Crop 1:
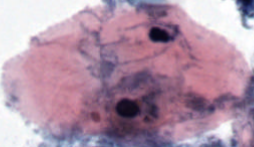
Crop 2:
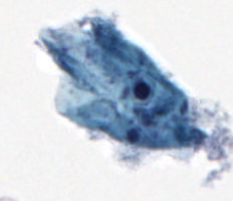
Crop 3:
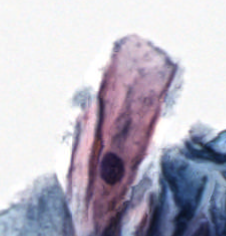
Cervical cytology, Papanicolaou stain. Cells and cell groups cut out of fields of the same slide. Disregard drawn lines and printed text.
{"crop_1": "superficial squamous cell(s)", "crop_2": "superficial squamous cell(s)", "crop_3": "superficial squamous cell(s)"}